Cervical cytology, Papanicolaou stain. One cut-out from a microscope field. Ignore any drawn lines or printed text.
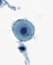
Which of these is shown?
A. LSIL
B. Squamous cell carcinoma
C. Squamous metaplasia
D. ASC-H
C. Squamous metaplasia